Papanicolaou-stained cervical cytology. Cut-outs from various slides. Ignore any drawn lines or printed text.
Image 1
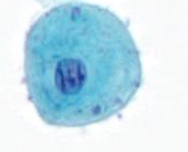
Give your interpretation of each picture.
Read as squamous metaplasia.
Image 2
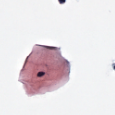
Superficial squamous cell(s). Category: normal cellular component.
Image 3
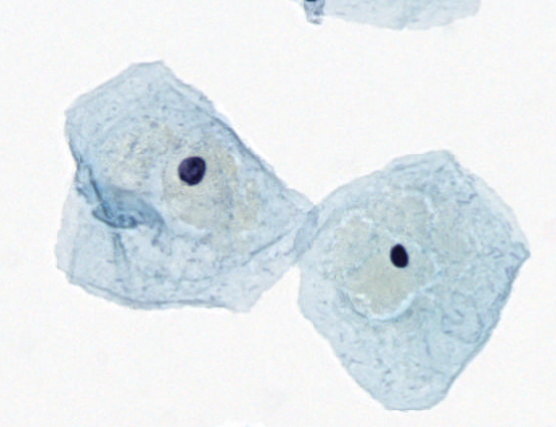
Intermediate squamous cell(s).
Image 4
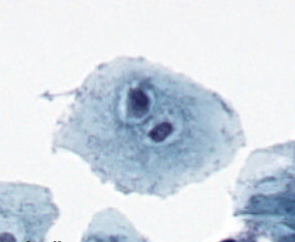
Read as squamous cell(s) with a perinuclear halo.
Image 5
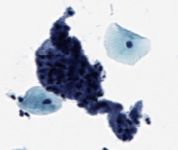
The finding here is endocervical glandular cell(s).
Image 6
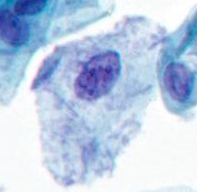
The finding here is low-grade squamous intraepithelial lesion (LSIL).
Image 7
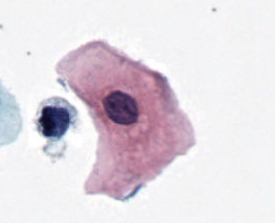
The finding here is intermediate squamous cell(s).
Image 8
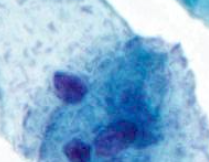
This shows Gardnerella vaginalis (shift in flora suggestive of bacterial vaginosis).